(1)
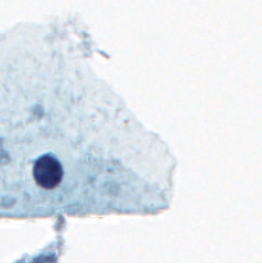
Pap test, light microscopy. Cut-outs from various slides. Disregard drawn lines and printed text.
{"finding": "intermediate squamous cell(s)", "category": "normal cellular component"}
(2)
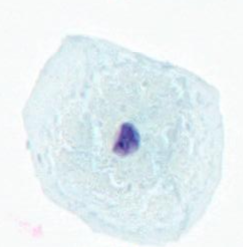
{"finding": "intermediate squamous cell(s)", "category": "normal cellular component"}
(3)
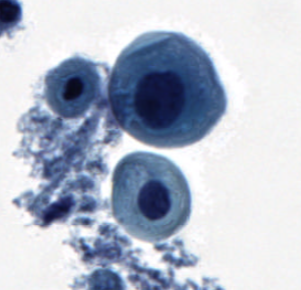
{"finding": "parabasal cell(s)", "category": "normal cellular component"}
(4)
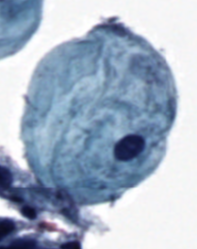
{"finding": "intermediate squamous cell(s)", "category": "normal cellular component"}
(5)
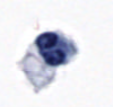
{"finding": "neutrophil(s)"}